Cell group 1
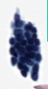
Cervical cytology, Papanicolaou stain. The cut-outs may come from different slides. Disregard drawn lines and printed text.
Endocervical glandular cell(s).
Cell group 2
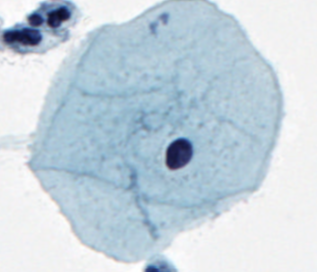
Read as superficial squamous cell(s).
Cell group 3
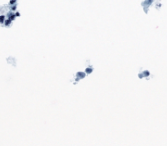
The finding here is Trichomonas vaginalis.
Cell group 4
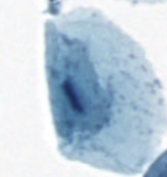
Read as superficial squamous cell(s).
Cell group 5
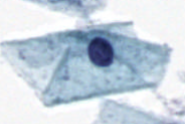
The finding here is intermediate squamous cell(s).